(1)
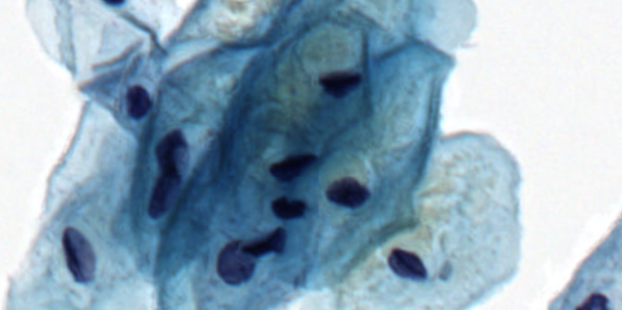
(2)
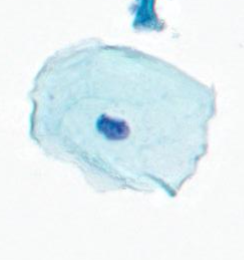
Papanicolaou-stained cervical cytology.
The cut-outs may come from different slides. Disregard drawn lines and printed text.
Image 1: intermediate squamous cell(s)
Image 2: intermediate squamous cell(s)